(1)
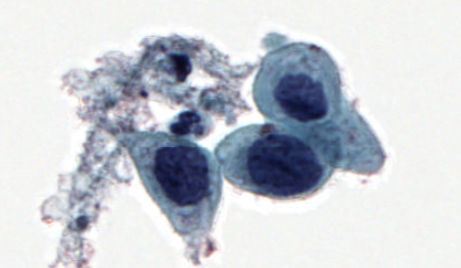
Gynecologic cytology (Pap test).
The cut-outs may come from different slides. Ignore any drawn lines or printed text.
Finding: high-grade squamous intraepithelial lesion (HSIL)
Category: epithelial cell abnormality, squamous
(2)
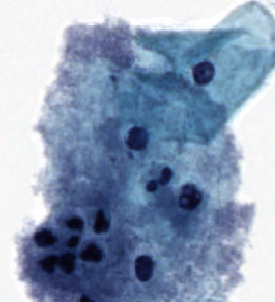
Finding: Gardnerella vaginalis (shift in flora suggestive of bacterial vaginosis)
Category: organism
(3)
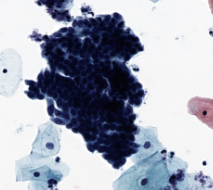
Finding: parabasal cell(s)
Category: normal cellular component
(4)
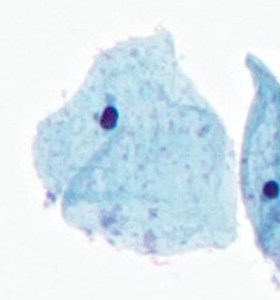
Finding: superficial squamous cell(s)
Category: normal cellular component